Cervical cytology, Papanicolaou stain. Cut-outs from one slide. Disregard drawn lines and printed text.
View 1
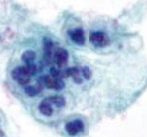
{"finding": "neutrophil(s)"}
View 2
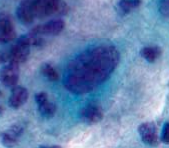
{"finding": "ASC-H", "category": "epithelial cell abnormality, squamous"}
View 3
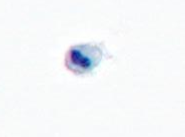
{"finding": "neutrophil(s)"}
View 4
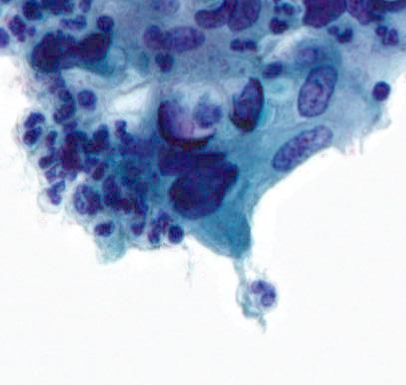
{"finding": "HSIL", "category": "epithelial cell abnormality, squamous"}
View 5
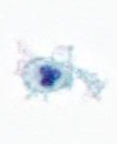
{"finding": "neutrophil(s)"}
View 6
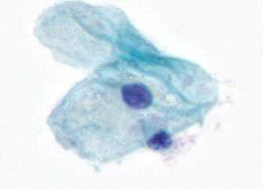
{"finding": "intermediate squamous cell(s)", "category": "normal cellular component"}